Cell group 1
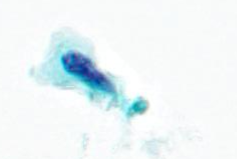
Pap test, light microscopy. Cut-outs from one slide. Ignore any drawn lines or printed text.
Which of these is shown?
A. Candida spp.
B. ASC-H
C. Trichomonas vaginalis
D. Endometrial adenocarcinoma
B. ASC-H
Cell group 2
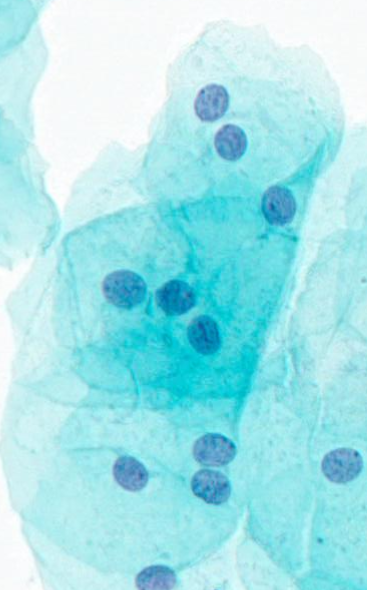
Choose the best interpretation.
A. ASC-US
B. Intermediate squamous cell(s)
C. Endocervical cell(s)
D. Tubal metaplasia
B. Intermediate squamous cell(s)